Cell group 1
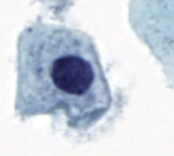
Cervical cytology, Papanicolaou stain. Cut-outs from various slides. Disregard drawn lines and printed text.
{"finding": "ASC-US", "category": "epithelial cell abnormality, squamous"}
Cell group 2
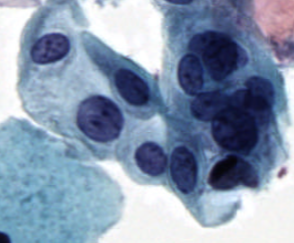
{"finding": "HSIL", "category": "epithelial cell abnormality, squamous"}
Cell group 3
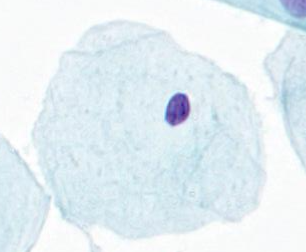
{"finding": "intermediate squamous cell(s)", "category": "normal cellular component"}
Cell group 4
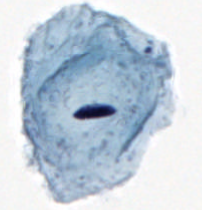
{"finding": "superficial squamous cell(s)", "category": "normal cellular component"}
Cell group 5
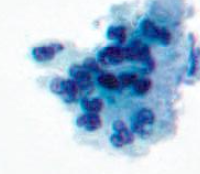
{"finding": "neutrophil(s)"}
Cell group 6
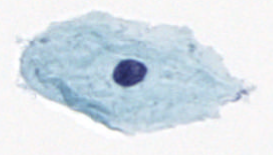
{"finding": "intermediate squamous cell(s)", "category": "normal cellular component"}